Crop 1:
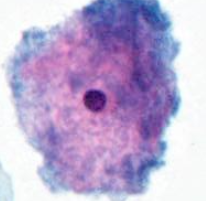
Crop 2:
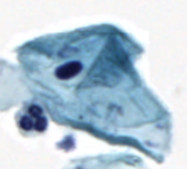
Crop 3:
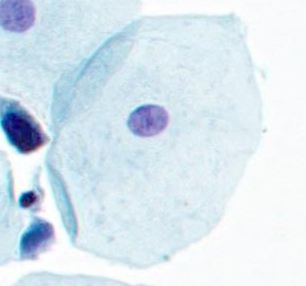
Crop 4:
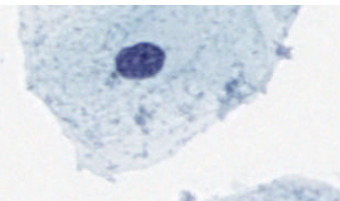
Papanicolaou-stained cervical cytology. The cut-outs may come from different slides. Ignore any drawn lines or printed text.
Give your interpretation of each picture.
Crop 1: Gardnerella vaginalis (shift in flora suggestive of bacterial vaginosis)
Crop 2: superficial squamous cell(s)
Crop 3: intermediate squamous cell(s)
Crop 4: intermediate squamous cell(s)